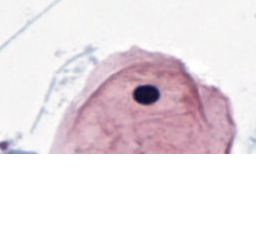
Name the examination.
Pap test, light microscopy.
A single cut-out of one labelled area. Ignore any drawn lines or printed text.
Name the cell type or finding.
This shows superficial squamous cell(s).